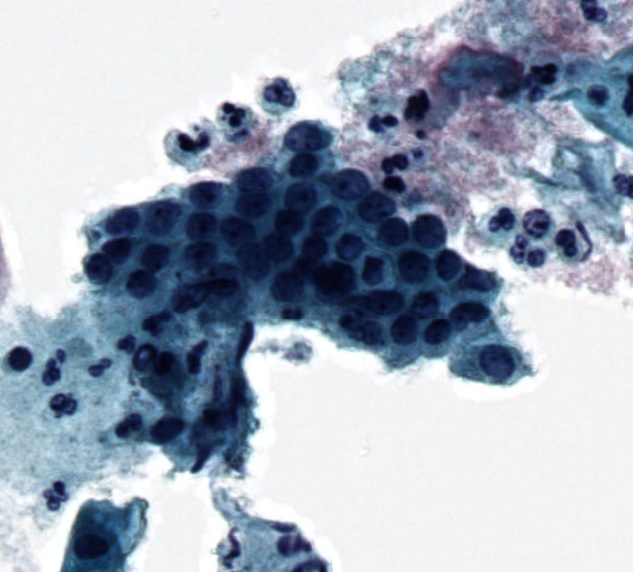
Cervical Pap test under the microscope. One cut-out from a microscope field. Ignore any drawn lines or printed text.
Interpretation: endocervical glandular cell(s).